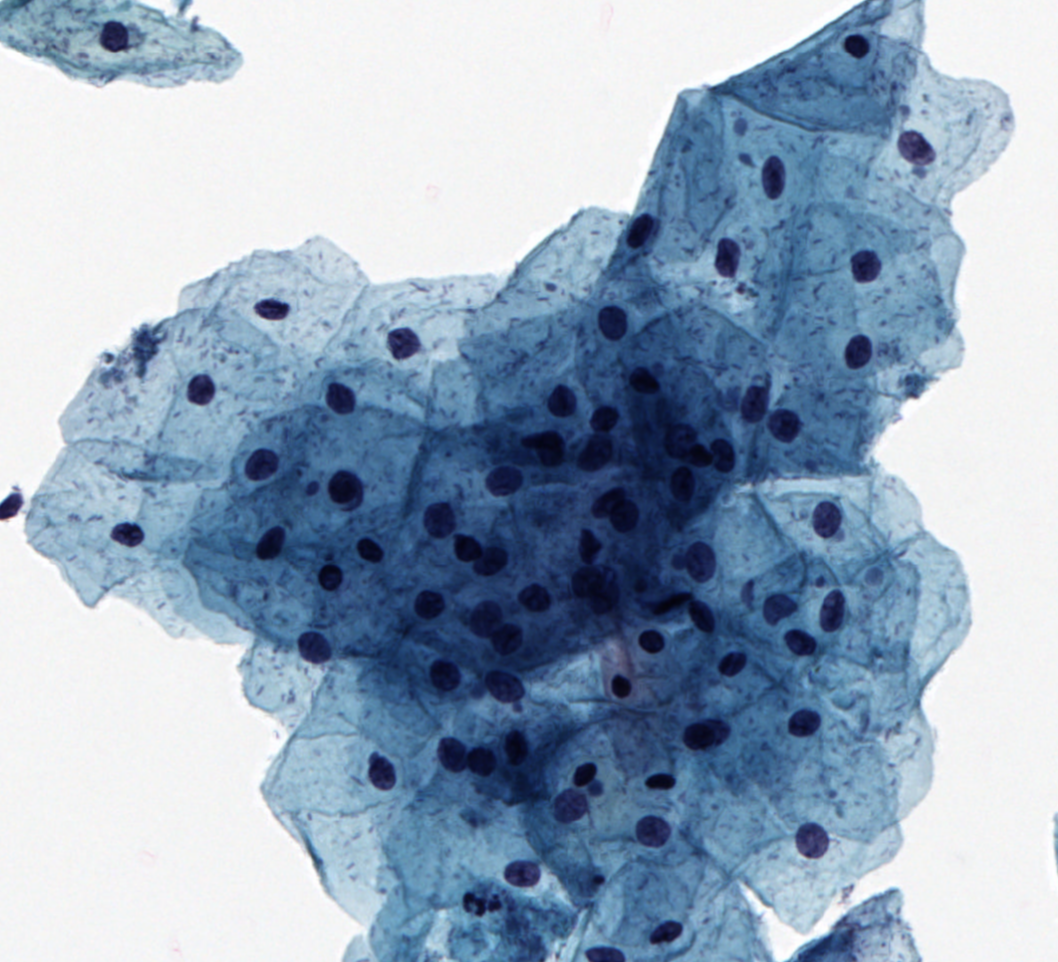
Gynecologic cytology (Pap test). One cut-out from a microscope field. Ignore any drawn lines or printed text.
This shows intermediate squamous cell(s).